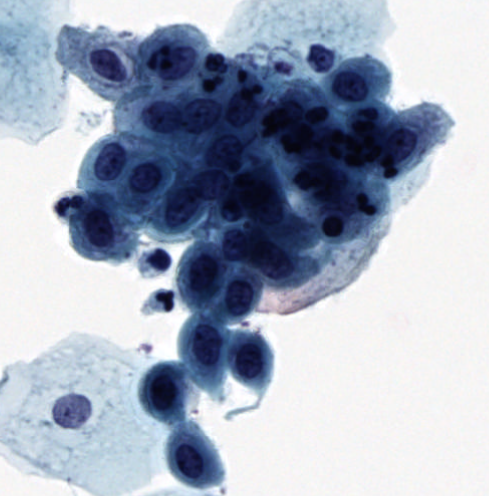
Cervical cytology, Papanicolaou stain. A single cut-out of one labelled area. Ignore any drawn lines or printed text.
This shows squamous metaplasia.